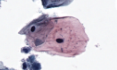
Papanicolaou-stained cervical cytology.
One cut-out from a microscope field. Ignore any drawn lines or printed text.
Finding: superficial squamous cell(s)
Category: normal cellular component